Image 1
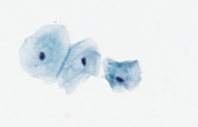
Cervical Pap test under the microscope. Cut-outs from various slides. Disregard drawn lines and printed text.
Finding: superficial squamous cell(s)
Category: normal cellular component
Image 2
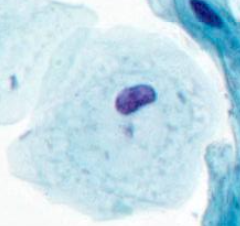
Finding: superficial squamous cell(s)
Category: normal cellular component
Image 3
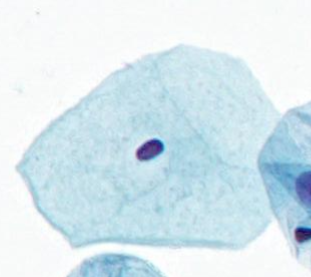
Finding: superficial squamous cell(s)
Category: normal cellular component